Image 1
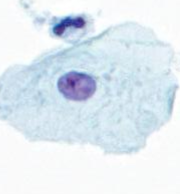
Cervical cytology, Papanicolaou stain.
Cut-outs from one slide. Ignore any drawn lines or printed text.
{"finding": "intermediate squamous cell(s)", "category": "normal cellular component"}
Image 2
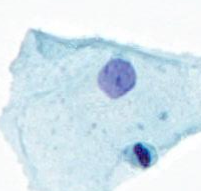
{"finding": "intermediate squamous cell(s)", "category": "normal cellular component"}
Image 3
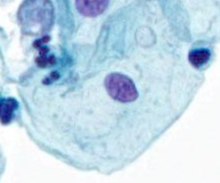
{"finding": "intermediate squamous cell(s)", "category": "normal cellular component"}
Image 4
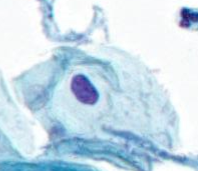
{"finding": "intermediate squamous cell(s)", "category": "normal cellular component"}